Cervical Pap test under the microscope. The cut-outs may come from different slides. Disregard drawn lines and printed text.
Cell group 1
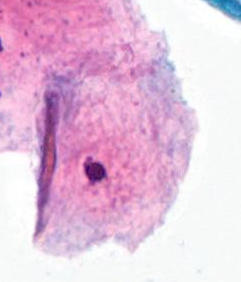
The finding here is superficial squamous cell(s).
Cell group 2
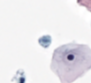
This shows Trichomonas vaginalis.
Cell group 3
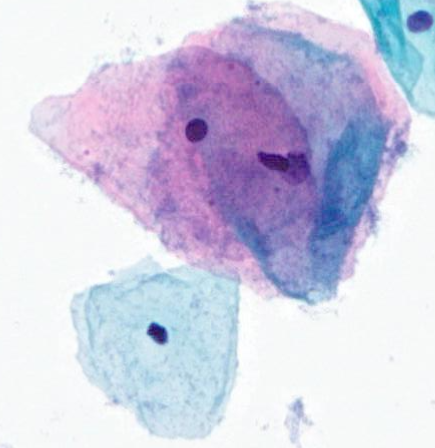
Read as superficial squamous cell(s).
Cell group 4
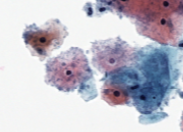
Interpretation: Gardnerella vaginalis (shift in flora suggestive of bacterial vaginosis).